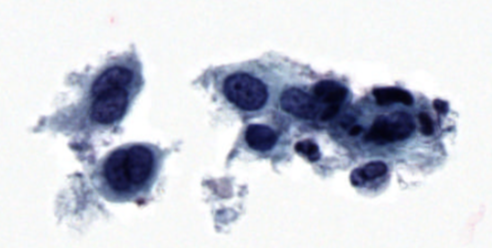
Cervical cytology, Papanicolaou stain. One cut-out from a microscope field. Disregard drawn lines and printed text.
Finding: HSIL
Category: epithelial cell abnormality, squamous